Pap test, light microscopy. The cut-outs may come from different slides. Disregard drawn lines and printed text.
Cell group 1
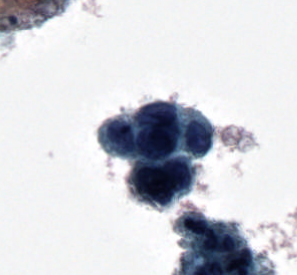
The finding here is atypical glandular cells, NOS.
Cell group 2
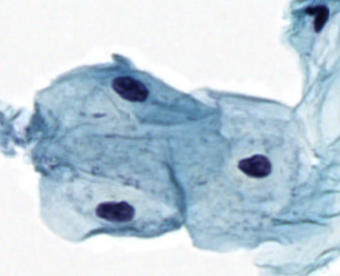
Seen here: intermediate squamous cell(s) (category: normal cellular component).
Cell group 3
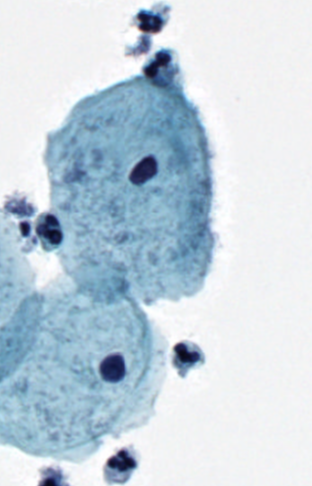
Superficial squamous cell(s).